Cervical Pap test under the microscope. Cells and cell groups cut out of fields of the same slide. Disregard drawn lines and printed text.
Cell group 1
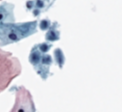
Trichomonas vaginalis. Category: organism.
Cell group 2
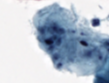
Seen here: Trichomonas vaginalis (category: organism).
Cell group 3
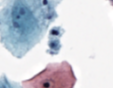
Interpretation: Trichomonas vaginalis.
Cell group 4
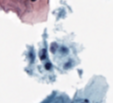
Seen here: Trichomonas vaginalis (category: organism).
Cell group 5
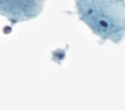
The finding here is Trichomonas vaginalis.
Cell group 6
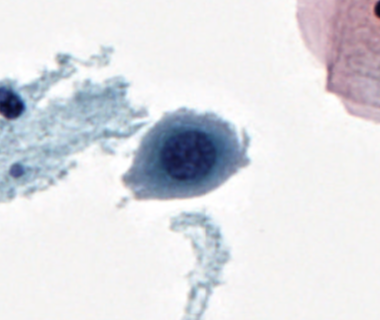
The finding here is basal cell(s).
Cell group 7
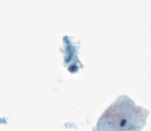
Trichomonas vaginalis. Category: organism.
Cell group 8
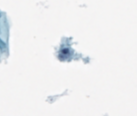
Trichomonas vaginalis. Category: organism.